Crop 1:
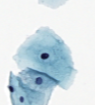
Cervical Pap test under the microscope.
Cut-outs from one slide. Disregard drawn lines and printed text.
Superficial squamous cell(s).
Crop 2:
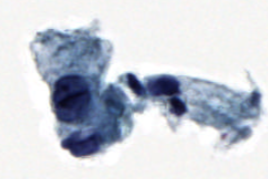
Read as endocervical glandular cell(s).
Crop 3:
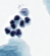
This shows neutrophil(s).